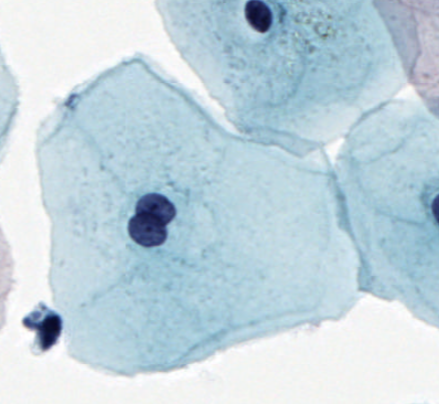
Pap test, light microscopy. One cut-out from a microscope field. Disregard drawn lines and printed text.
Finding: intermediate squamous cell(s)
Category: normal cellular component